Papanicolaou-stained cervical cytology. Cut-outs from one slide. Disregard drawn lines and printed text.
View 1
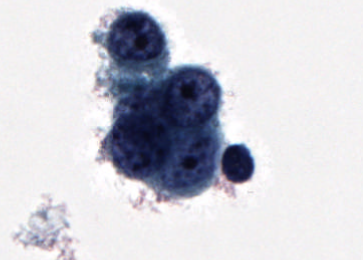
Adenocarcinoma, not otherwise specified.
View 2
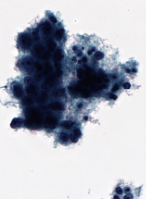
The finding here is atypical glandular cells, favor neoplastic (AGC-FN).
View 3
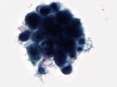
Interpretation: adenocarcinoma, not otherwise specified.
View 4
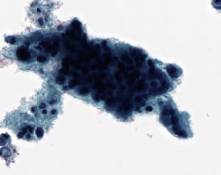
Seen here: atypical glandular cells, favor neoplastic (AGC-FN) (category: epithelial cell abnormality, glandular).
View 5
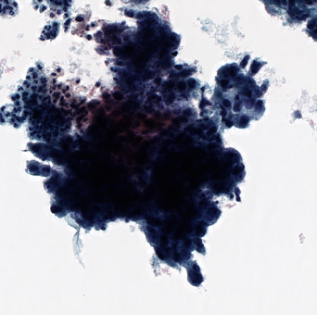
The finding here is atypical glandular cells, favor neoplastic (AGC-FN).